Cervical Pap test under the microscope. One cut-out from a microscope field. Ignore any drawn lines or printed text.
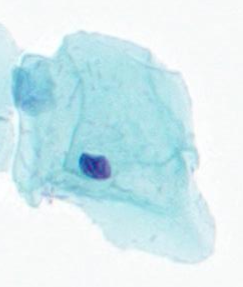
Finding: intermediate squamous cell(s)
Category: normal cellular component